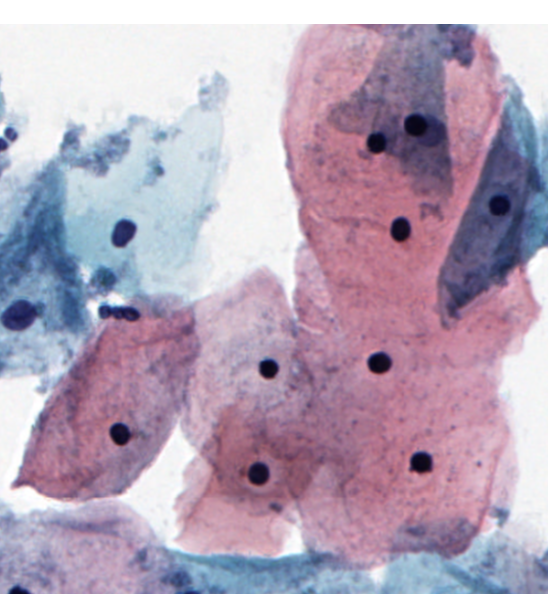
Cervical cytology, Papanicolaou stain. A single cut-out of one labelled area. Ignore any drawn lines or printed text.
This shows superficial squamous cell(s).